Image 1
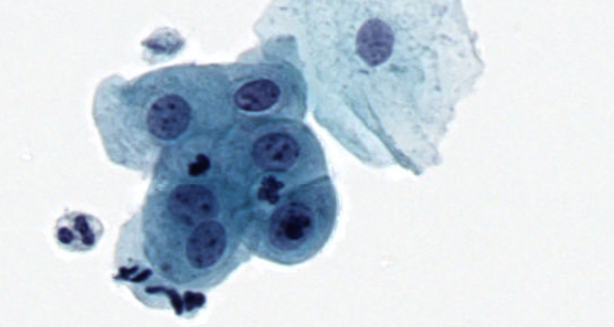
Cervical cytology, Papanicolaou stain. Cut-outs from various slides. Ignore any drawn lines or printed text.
Squamous metaplasia. Category: non-neoplastic finding.
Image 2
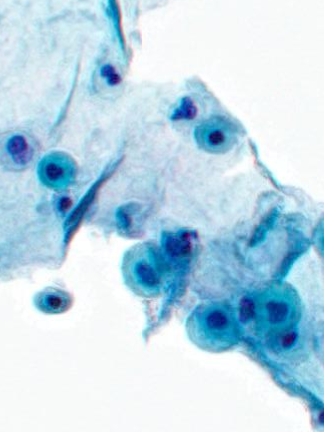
Parabasal cell(s).
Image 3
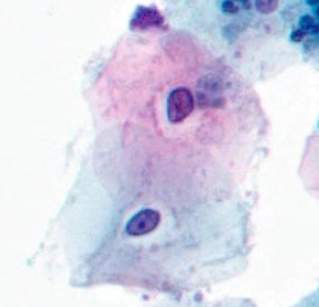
Atypical squamous cells of undetermined significance (ASC-US).